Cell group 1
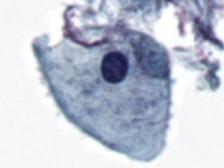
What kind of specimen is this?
Pap test, light microscopy.
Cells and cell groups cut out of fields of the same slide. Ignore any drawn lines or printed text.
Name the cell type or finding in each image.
Intermediate squamous cell(s).
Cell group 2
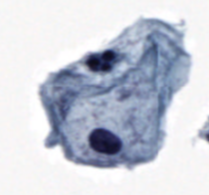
Read as intermediate squamous cell(s).
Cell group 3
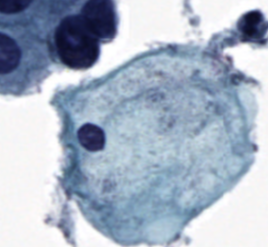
The finding here is superficial squamous cell(s).
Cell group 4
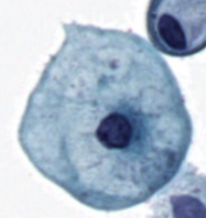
This shows intermediate squamous cell(s).
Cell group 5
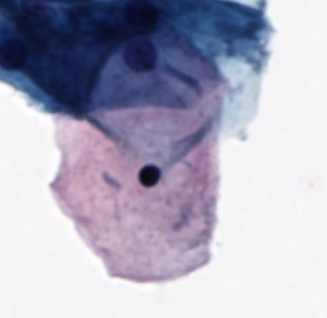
Interpretation: superficial squamous cell(s).